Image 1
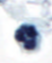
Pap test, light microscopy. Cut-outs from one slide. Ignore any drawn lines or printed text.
The finding here is polymorphonuclear neutrophil(s).
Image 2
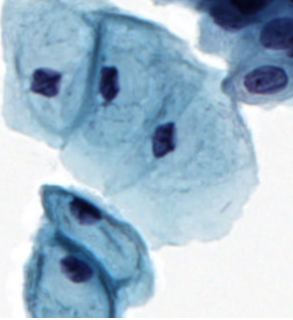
Interpretation: intermediate squamous cell(s).
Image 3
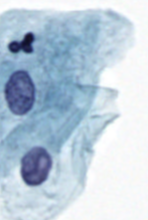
Intermediate squamous cell(s).
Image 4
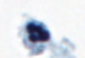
This shows polymorphonuclear neutrophil(s).
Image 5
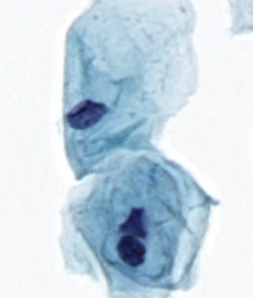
This shows intermediate squamous cell(s).